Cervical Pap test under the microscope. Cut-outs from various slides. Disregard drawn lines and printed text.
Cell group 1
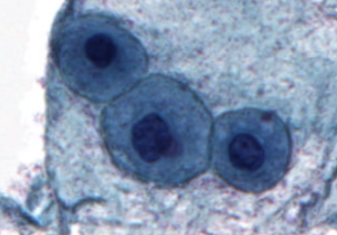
Finding: parabasal cell(s)
Category: normal cellular component
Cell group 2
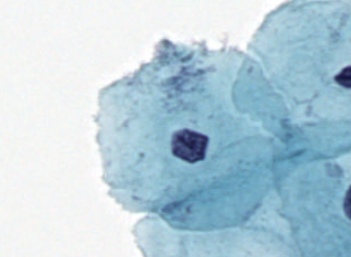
Finding: intermediate squamous cell(s)
Category: normal cellular component
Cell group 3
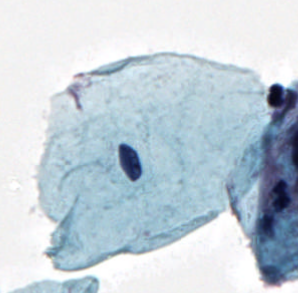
Finding: intermediate squamous cell(s)
Category: normal cellular component
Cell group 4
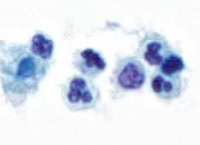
Finding: polymorphonuclear neutrophil(s)
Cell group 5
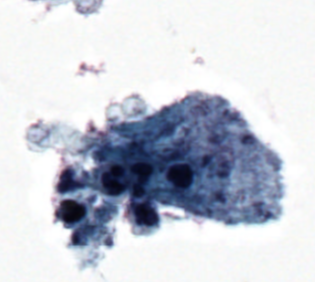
Finding: Gardnerella vaginalis
Category: organism